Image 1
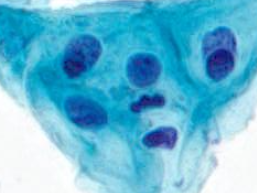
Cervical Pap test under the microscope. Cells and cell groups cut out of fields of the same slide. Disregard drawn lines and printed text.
Seen here: atypical squamous cells of undetermined significance (ASC-US) (category: epithelial cell abnormality, squamous).
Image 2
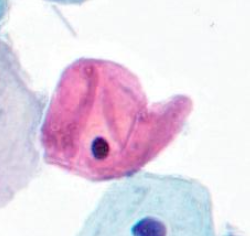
Superficial squamous cell(s).
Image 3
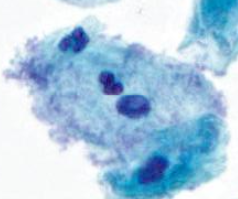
Gardnerella vaginalis (shift in flora suggestive of bacterial vaginosis). Category: organism.
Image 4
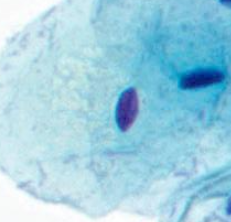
This shows superficial squamous cell(s).
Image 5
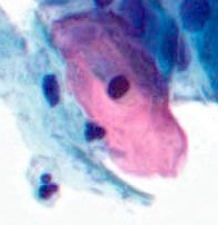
Superficial squamous cell(s).
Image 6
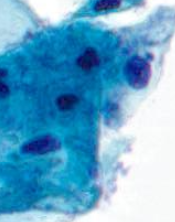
Seen here: Gardnerella vaginalis (shift in flora suggestive of bacterial vaginosis) (category: organism).